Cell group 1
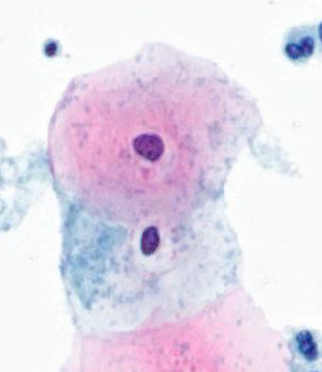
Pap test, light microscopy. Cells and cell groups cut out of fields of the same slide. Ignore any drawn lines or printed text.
This shows superficial squamous cell(s).
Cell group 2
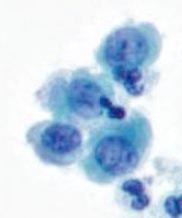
Interpretation: ASC-H.
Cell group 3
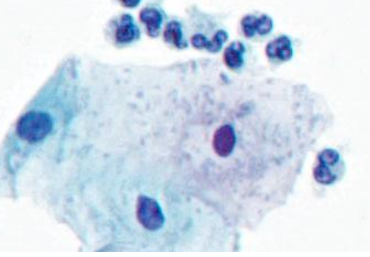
The finding here is superficial squamous cell(s).
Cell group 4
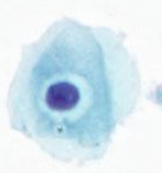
This shows ASC-US.
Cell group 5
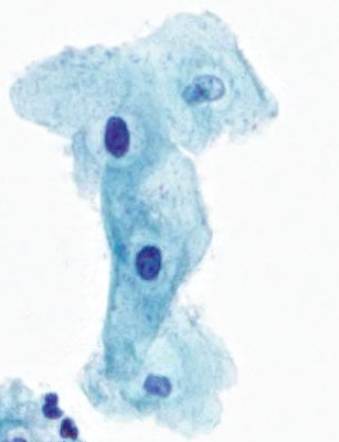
Superficial squamous cell(s).